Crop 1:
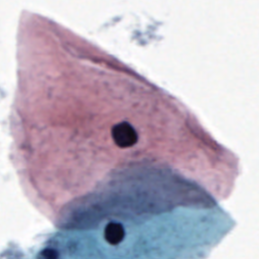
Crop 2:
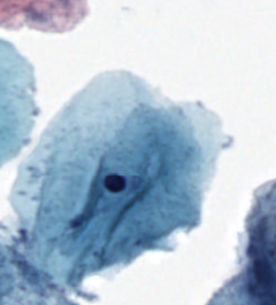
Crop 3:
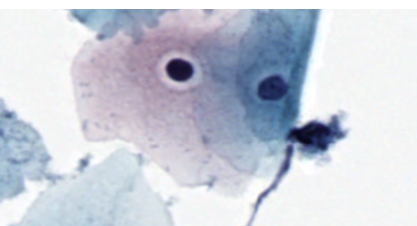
Pap test, light microscopy.
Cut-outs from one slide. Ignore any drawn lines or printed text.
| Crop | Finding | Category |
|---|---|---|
| 1 | superficial squamous cell(s) | normal cellular component |
| 2 | superficial squamous cell(s) | normal cellular component |
| 3 | intermediate squamous cell(s) | normal cellular component |